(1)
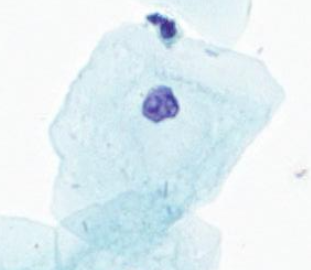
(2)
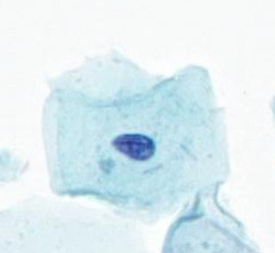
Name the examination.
Pap test, light microscopy.
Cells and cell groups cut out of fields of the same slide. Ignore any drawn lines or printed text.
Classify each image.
Image 1: superficial squamous cell(s)
Image 2: superficial squamous cell(s)